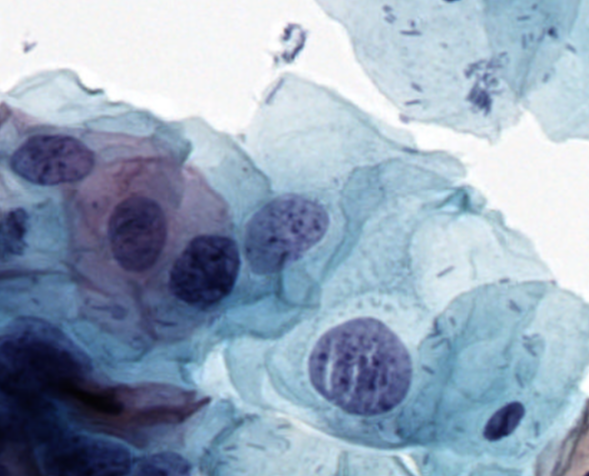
Pap test, light microscopy.
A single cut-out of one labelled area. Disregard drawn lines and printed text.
LSIL.